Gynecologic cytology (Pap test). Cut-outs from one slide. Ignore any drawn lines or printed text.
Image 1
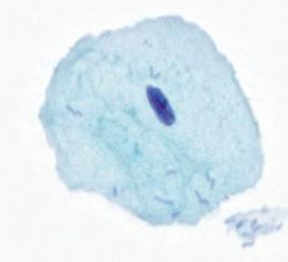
The finding here is superficial squamous cell(s).
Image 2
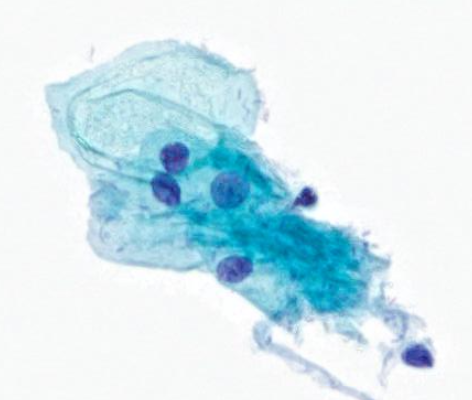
Seen here: intermediate squamous cell(s) (category: normal cellular component).
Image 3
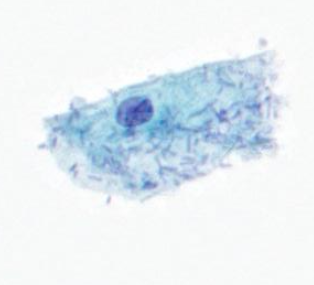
Seen here: intermediate squamous cell(s) (category: normal cellular component).